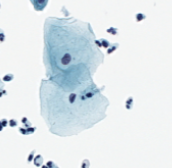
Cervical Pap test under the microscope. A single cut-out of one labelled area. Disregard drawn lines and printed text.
Interpretation: intermediate squamous cell(s).